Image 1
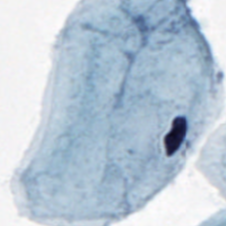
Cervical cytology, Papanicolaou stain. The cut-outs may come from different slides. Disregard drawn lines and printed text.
{"finding": "superficial squamous cell(s)", "category": "normal cellular component"}
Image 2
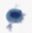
{"finding": "squamous metaplasia", "category": "non-neoplastic finding"}
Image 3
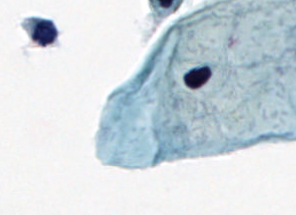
{"finding": "intermediate squamous cell(s)", "category": "normal cellular component"}